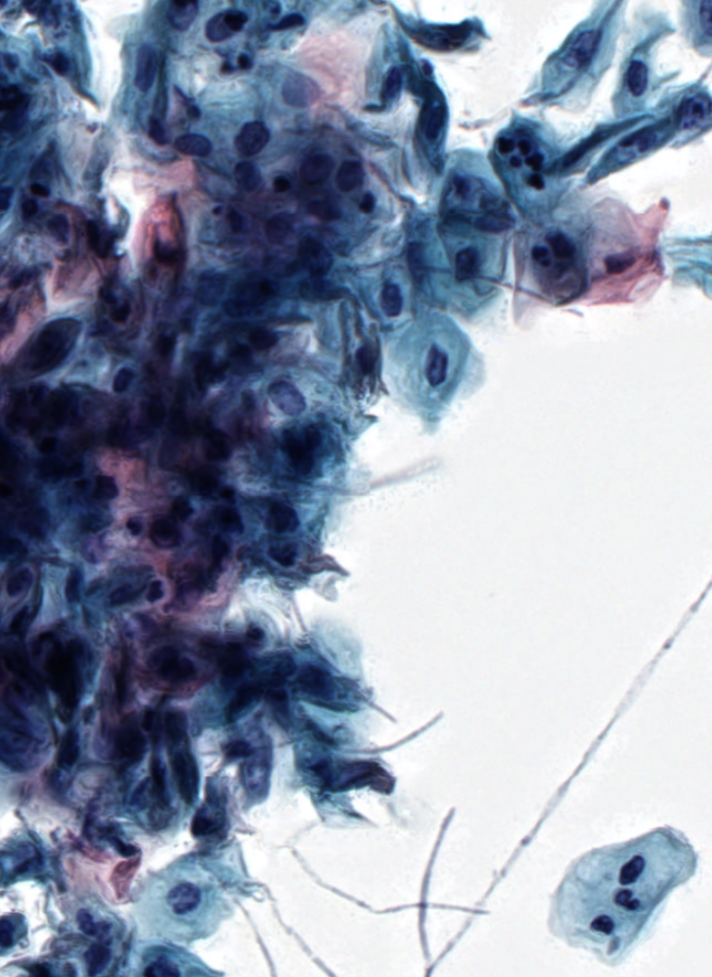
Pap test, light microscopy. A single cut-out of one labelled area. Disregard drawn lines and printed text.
This shows Candida spp.